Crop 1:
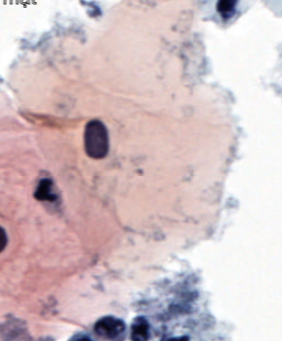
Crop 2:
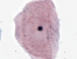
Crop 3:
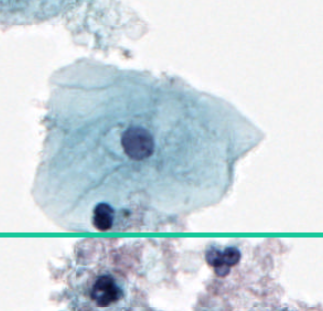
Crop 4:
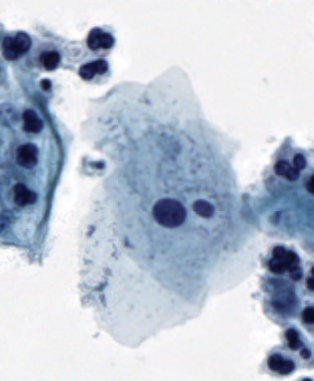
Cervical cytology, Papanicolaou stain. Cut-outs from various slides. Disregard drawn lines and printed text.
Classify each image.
Crop 1: superficial squamous cell(s)
Crop 2: superficial squamous cell(s)
Crop 3: intermediate squamous cell(s)
Crop 4: intermediate squamous cell(s)